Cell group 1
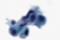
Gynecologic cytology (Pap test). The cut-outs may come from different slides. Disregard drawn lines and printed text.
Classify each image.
Read as squamous metaplasia.
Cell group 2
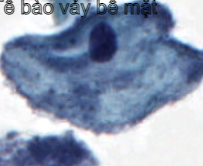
Interpretation: superficial squamous cell(s).
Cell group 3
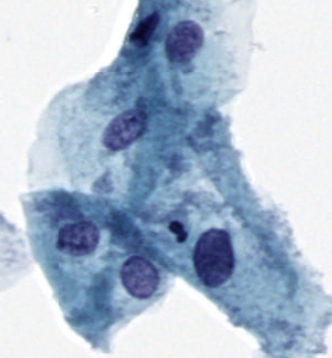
Read as intermediate squamous cell(s).
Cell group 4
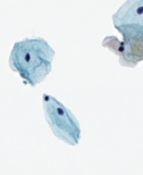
Superficial squamous cell(s). Category: normal cellular component.
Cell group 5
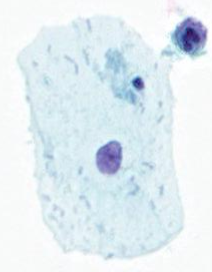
Intermediate squamous cell(s).